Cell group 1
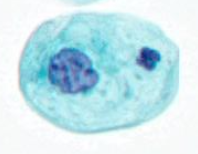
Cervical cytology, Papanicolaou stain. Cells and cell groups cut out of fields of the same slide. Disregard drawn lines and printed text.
Interpretation: atypical squamous cells, cannot exclude HSIL (ASC-H).
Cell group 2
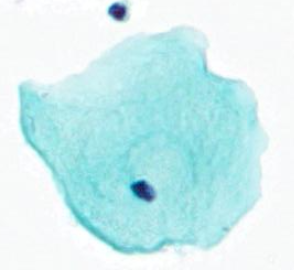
Seen here: superficial squamous cell(s) (category: normal cellular component).
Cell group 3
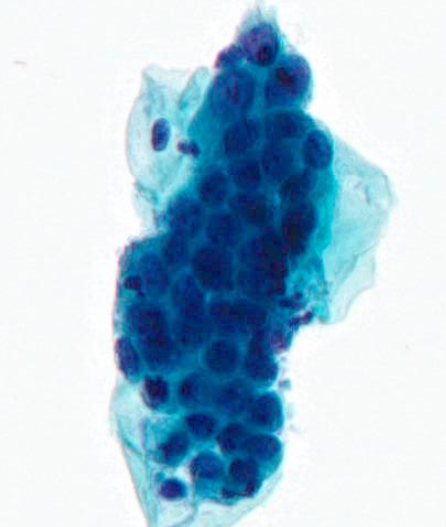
Endocervical glandular cell(s).
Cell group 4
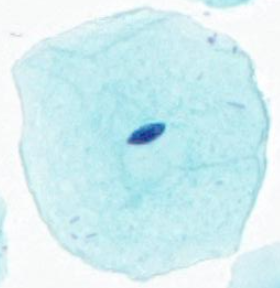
Read as superficial squamous cell(s).
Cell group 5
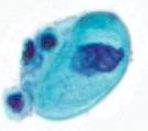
Seen here: atypical squamous cells, cannot exclude HSIL (ASC-H) (category: epithelial cell abnormality, squamous).
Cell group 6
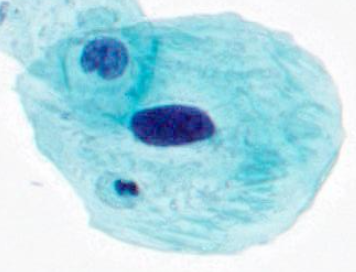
LSIL. Category: epithelial cell abnormality, squamous.
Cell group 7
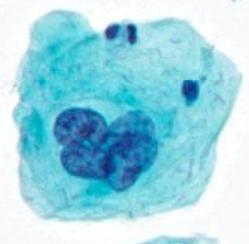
The finding here is LSIL.
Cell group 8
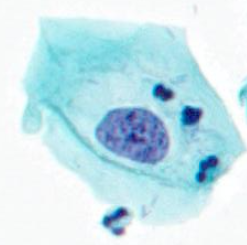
Interpretation: LSIL.